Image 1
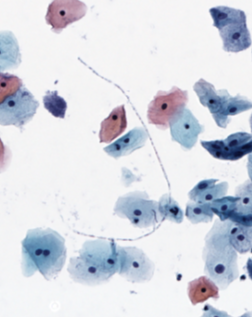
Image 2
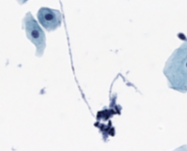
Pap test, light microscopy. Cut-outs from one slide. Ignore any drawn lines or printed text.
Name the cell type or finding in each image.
Image 1: fungal organisms morphologically consistent with Candida spp.
Image 2: fungal organisms morphologically consistent with Candida spp.